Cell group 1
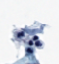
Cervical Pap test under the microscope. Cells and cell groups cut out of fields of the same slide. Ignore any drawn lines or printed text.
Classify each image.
Read as neutrophil(s).
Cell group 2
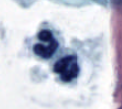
Neutrophil(s).
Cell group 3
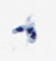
This shows neutrophil(s).
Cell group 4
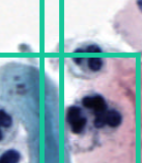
This shows neutrophil(s).
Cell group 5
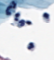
Read as neutrophil(s).